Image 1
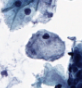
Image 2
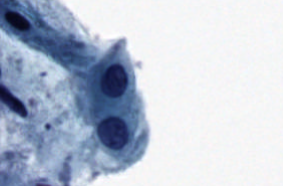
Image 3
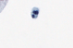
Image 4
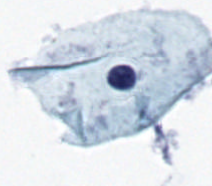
Pap test, light microscopy.
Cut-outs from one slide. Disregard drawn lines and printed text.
Image 1: shift in flora suggestive of bacterial vaginosis
Image 2: squamous metaplasia
Image 3: neutrophil(s)
Image 4: intermediate squamous cell(s)